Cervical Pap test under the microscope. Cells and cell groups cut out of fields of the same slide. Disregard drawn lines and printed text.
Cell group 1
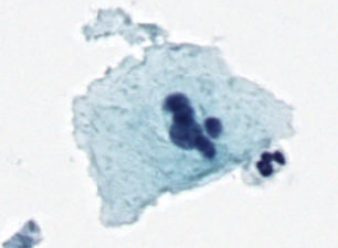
Finding: intermediate squamous cell(s)
Category: normal cellular component
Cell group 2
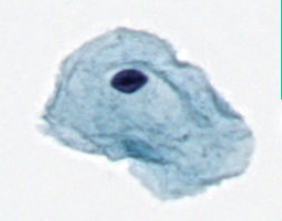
Finding: intermediate squamous cell(s)
Category: normal cellular component
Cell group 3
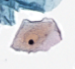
Finding: superficial squamous cell(s)
Category: normal cellular component
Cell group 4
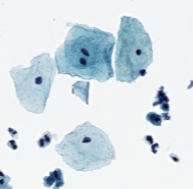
Finding: intermediate squamous cell(s)
Category: normal cellular component
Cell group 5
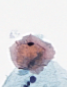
Finding: superficial squamous cell(s)
Category: normal cellular component